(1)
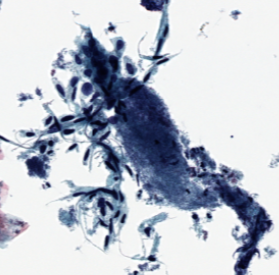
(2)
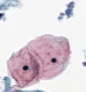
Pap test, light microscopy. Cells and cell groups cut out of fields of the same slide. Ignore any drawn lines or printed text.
{"image_1": "squamous cell carcinoma", "image_2": "superficial squamous cell(s)"}